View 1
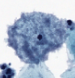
Gynecologic cytology (Pap test).
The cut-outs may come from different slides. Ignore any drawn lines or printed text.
Read as shift in flora suggestive of bacterial vaginosis.
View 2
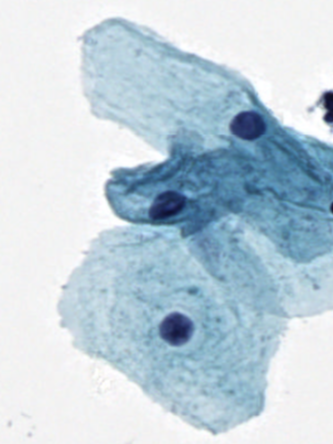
Intermediate squamous cell(s). Category: normal cellular component.
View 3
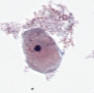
Interpretation: superficial squamous cell(s).
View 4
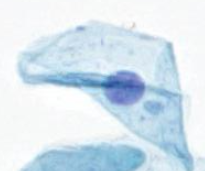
Seen here: intermediate squamous cell(s) (category: normal cellular component).
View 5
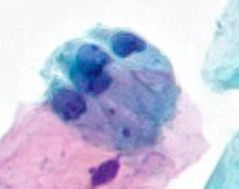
Endocervical cell(s). Category: normal cellular component.
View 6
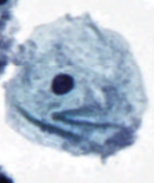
This shows superficial squamous cell(s).
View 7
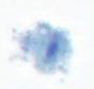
Trichomonas vaginalis. Category: organism.
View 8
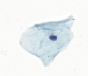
This shows intermediate squamous cell(s).